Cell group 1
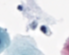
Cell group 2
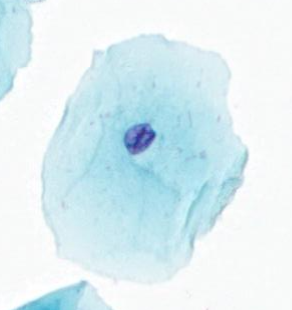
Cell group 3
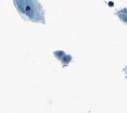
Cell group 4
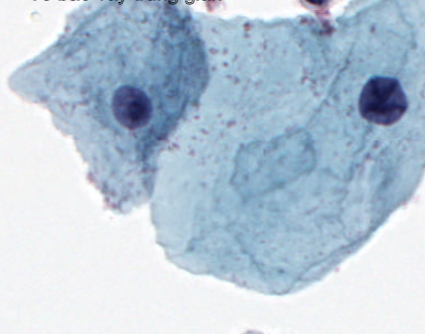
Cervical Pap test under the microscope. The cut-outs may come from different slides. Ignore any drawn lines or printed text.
Cell group 1: Trichomonas vaginalis
Cell group 2: intermediate squamous cell(s)
Cell group 3: Trichomonas vaginalis
Cell group 4: intermediate squamous cell(s)